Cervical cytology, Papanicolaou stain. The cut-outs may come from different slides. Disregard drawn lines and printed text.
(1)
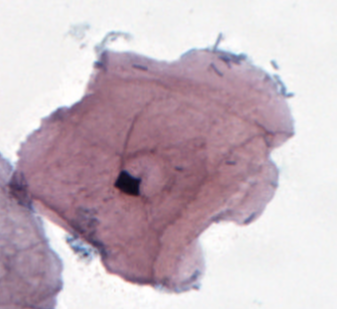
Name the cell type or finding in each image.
Seen here: superficial squamous cell(s) (category: normal cellular component).
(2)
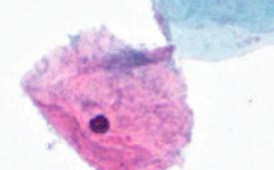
The finding here is Gardnerella vaginalis (shift in flora suggestive of bacterial vaginosis).
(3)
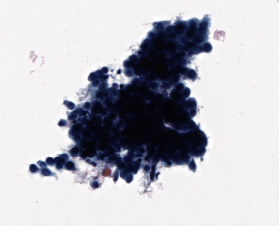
The finding here is ASC-H.
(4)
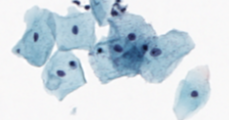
Seen here: intermediate squamous cell(s) (category: normal cellular component).
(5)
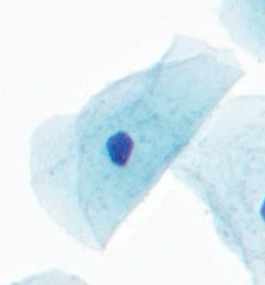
Seen here: intermediate squamous cell(s) (category: normal cellular component).